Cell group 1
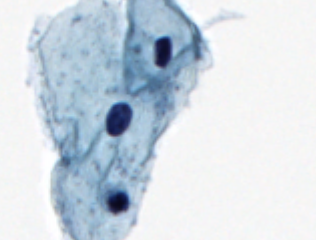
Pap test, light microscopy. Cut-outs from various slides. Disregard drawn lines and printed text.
{"finding": "intermediate squamous cell(s)", "category": "normal cellular component"}
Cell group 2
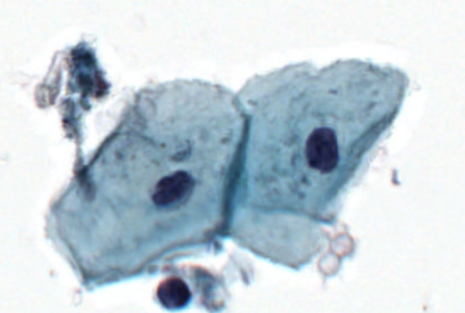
{"finding": "intermediate squamous cell(s)", "category": "normal cellular component"}